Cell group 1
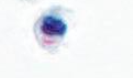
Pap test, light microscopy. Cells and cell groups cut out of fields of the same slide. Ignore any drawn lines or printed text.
Finding: neutrophil(s)
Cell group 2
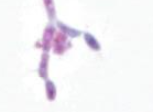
Finding: fungal organisms morphologically consistent with Candida spp.
Category: organism
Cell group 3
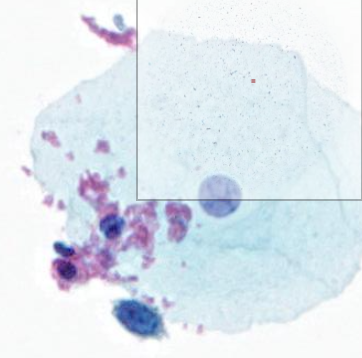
Finding: intermediate squamous cell(s)
Category: normal cellular component
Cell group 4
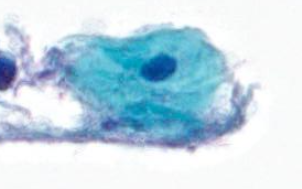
Finding: intermediate squamous cell(s)
Category: normal cellular component
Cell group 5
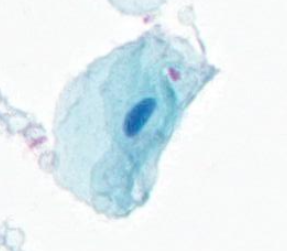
Finding: intermediate squamous cell(s)
Category: normal cellular component
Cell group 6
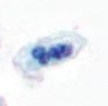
Finding: neutrophil(s)
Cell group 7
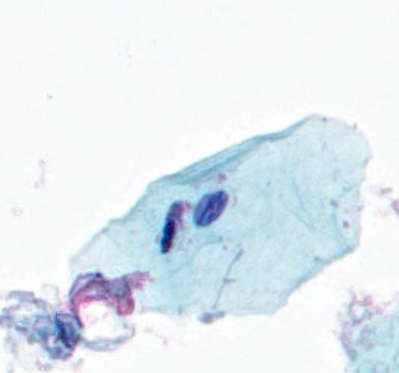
Finding: intermediate squamous cell(s)
Category: normal cellular component
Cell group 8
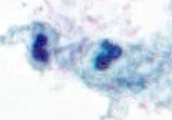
Finding: neutrophil(s)